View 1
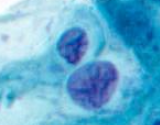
Gynecologic cytology (Pap test).
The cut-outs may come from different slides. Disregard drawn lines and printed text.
Read as atypical squamous cells, cannot exclude HSIL (ASC-H).
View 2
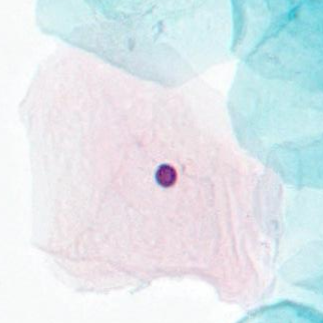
The finding here is superficial squamous cell(s).
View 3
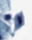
Read as squamous metaplasia.
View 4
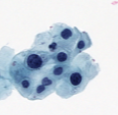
The finding here is LSIL.
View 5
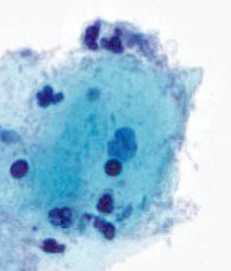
The finding here is Gardnerella vaginalis.
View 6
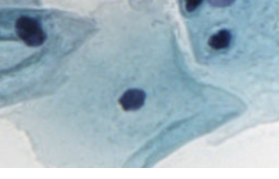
This shows superficial squamous cell(s).
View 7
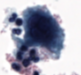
This shows HSV-infected cell(s).
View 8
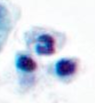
This shows neutrophil(s).